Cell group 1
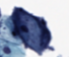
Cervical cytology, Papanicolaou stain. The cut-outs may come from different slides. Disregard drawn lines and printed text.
{"finding": "Gardnerella vaginalis", "category": "organism"}
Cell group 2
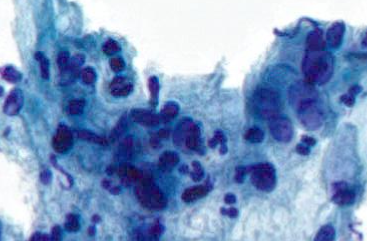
{"finding": "atypical glandular cells, favor neoplastic", "category": "epithelial cell abnormality, glandular"}
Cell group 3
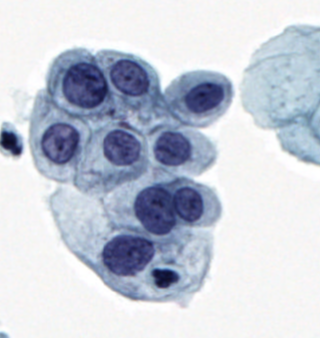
{"finding": "squamous metaplasia", "category": "non-neoplastic finding"}
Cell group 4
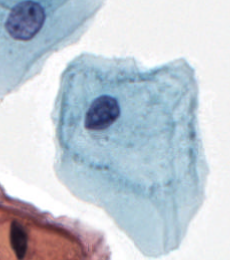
{"finding": "intermediate squamous cell(s)", "category": "normal cellular component"}